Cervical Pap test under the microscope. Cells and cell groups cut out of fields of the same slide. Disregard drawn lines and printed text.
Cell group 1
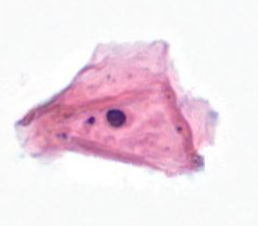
Superficial squamous cell(s).
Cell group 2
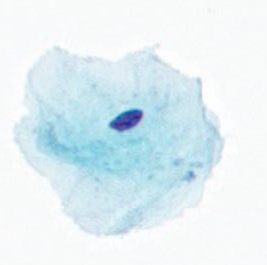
Seen here: intermediate squamous cell(s) (category: normal cellular component).
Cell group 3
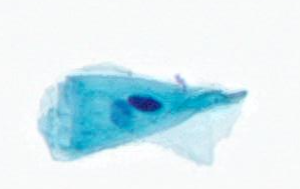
Superficial squamous cell(s). Category: normal cellular component.